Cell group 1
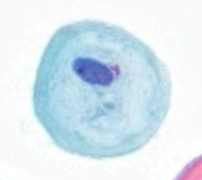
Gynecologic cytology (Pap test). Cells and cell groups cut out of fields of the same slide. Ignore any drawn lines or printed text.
{"finding": "intermediate squamous cell(s)", "category": "normal cellular component"}
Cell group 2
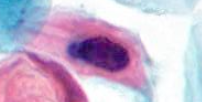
{"finding": "ASC-US", "category": "epithelial cell abnormality, squamous"}
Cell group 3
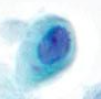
{"finding": "ASC-H", "category": "epithelial cell abnormality, squamous"}
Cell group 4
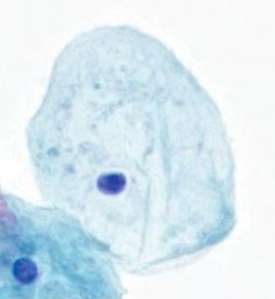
{"finding": "superficial squamous cell(s)", "category": "normal cellular component"}
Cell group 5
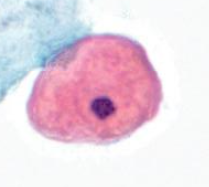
{"finding": "superficial squamous cell(s)", "category": "normal cellular component"}
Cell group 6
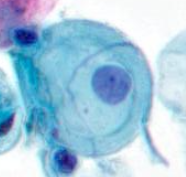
{"finding": "ASC-US", "category": "epithelial cell abnormality, squamous"}